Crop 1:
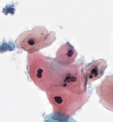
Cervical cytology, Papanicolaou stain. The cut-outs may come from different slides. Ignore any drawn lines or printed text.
The finding here is superficial squamous cell(s).
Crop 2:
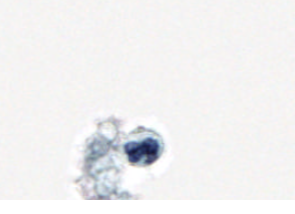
Neutrophil(s).
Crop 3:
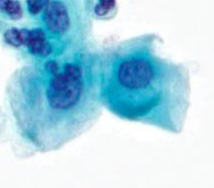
The finding here is intermediate squamous cell(s).